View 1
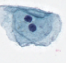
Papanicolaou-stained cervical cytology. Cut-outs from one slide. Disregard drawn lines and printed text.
The finding here is intermediate squamous cell(s).
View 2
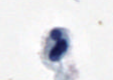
Interpretation: neutrophil(s).
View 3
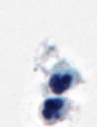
The finding here is neutrophil(s).
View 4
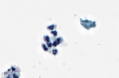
The finding here is neutrophil(s).
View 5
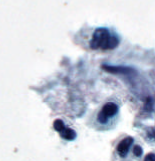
Read as neutrophil(s).